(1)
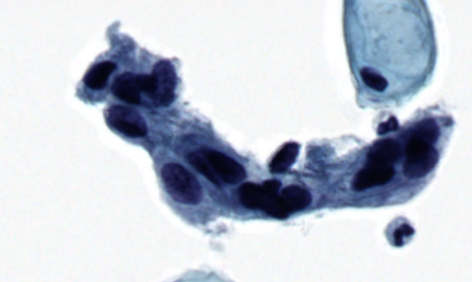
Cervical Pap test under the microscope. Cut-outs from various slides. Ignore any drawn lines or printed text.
{"finding": "ASC-H", "category": "epithelial cell abnormality, squamous"}
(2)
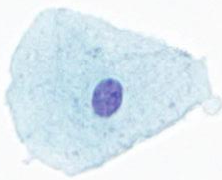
{"finding": "intermediate squamous cell(s)", "category": "normal cellular component"}
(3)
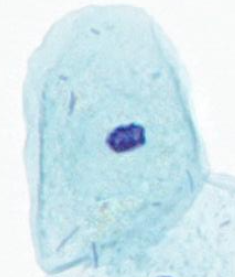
{"finding": "superficial squamous cell(s)", "category": "normal cellular component"}
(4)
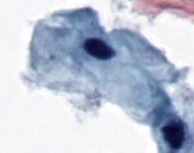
{"finding": "intermediate squamous cell(s)", "category": "normal cellular component"}
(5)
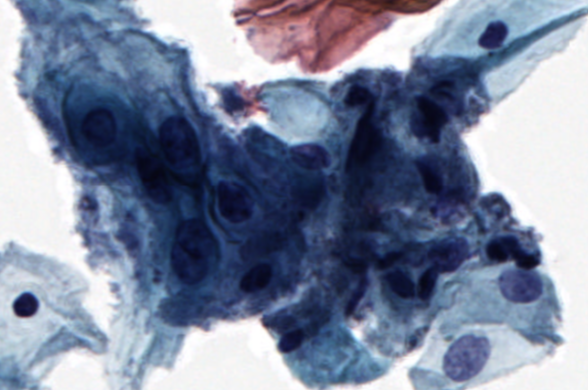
{"finding": "ASC-US", "category": "epithelial cell abnormality, squamous"}
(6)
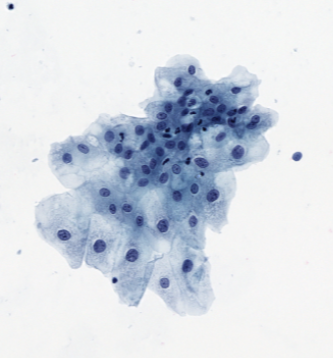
{"finding": "intermediate squamous cell(s)", "category": "normal cellular component"}
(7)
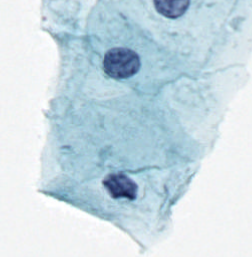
{"finding": "intermediate squamous cell(s)", "category": "normal cellular component"}
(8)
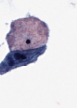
{"finding": "Gardnerella vaginalis", "category": "organism"}